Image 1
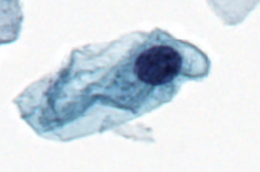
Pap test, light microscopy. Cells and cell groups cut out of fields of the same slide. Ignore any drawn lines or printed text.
Finding: ASC-US
Category: epithelial cell abnormality, squamous
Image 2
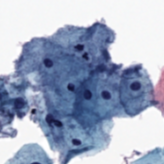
Finding: shift in flora suggestive of bacterial vaginosis
Category: organism
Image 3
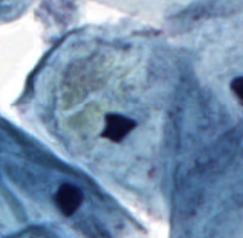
Finding: superficial squamous cell(s)
Category: normal cellular component
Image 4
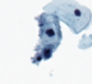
Finding: shift in flora suggestive of bacterial vaginosis
Category: organism
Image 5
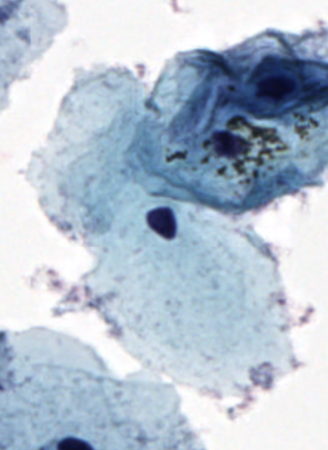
Finding: superficial squamous cell(s)
Category: normal cellular component
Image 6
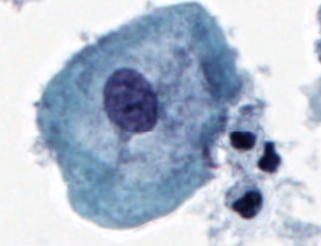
Finding: ASC-US
Category: epithelial cell abnormality, squamous